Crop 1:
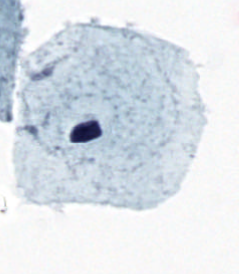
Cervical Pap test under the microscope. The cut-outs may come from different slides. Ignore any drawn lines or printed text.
Superficial squamous cell(s).
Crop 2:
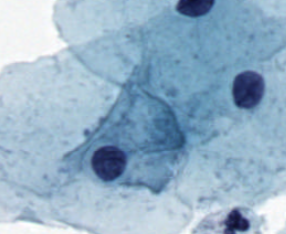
The finding here is intermediate squamous cell(s).
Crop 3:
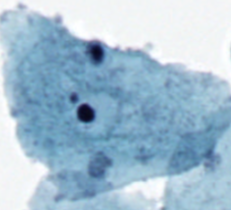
Superficial squamous cell(s). Category: normal cellular component.
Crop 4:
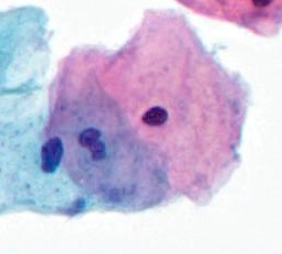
The finding here is superficial squamous cell(s).
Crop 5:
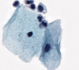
Intermediate squamous cell(s). Category: normal cellular component.
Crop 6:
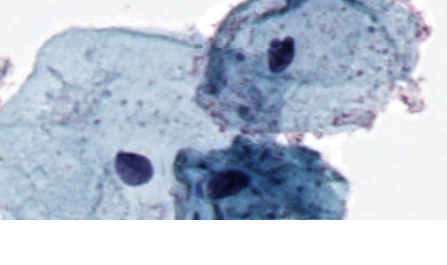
This shows intermediate squamous cell(s).
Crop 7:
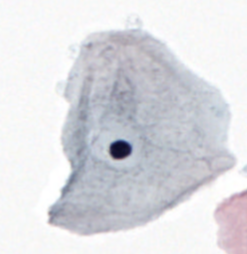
Read as superficial squamous cell(s).
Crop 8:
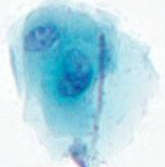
Read as intermediate squamous cell(s).